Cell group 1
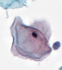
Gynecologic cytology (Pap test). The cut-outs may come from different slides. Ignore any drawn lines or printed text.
{"finding": "superficial squamous cell(s)", "category": "normal cellular component"}
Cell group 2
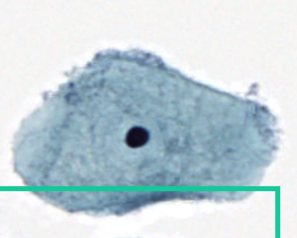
{"finding": "superficial squamous cell(s)", "category": "normal cellular component"}
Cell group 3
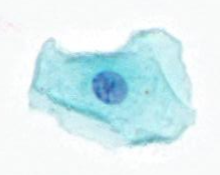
{"finding": "intermediate squamous cell(s)", "category": "normal cellular component"}
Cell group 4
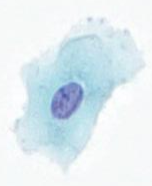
{"finding": "intermediate squamous cell(s)", "category": "normal cellular component"}
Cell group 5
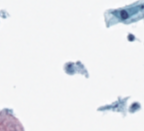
{"finding": "Trichomonas vaginalis", "category": "organism"}
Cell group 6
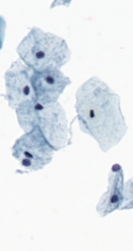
{"finding": "intermediate squamous cell(s)", "category": "normal cellular component"}